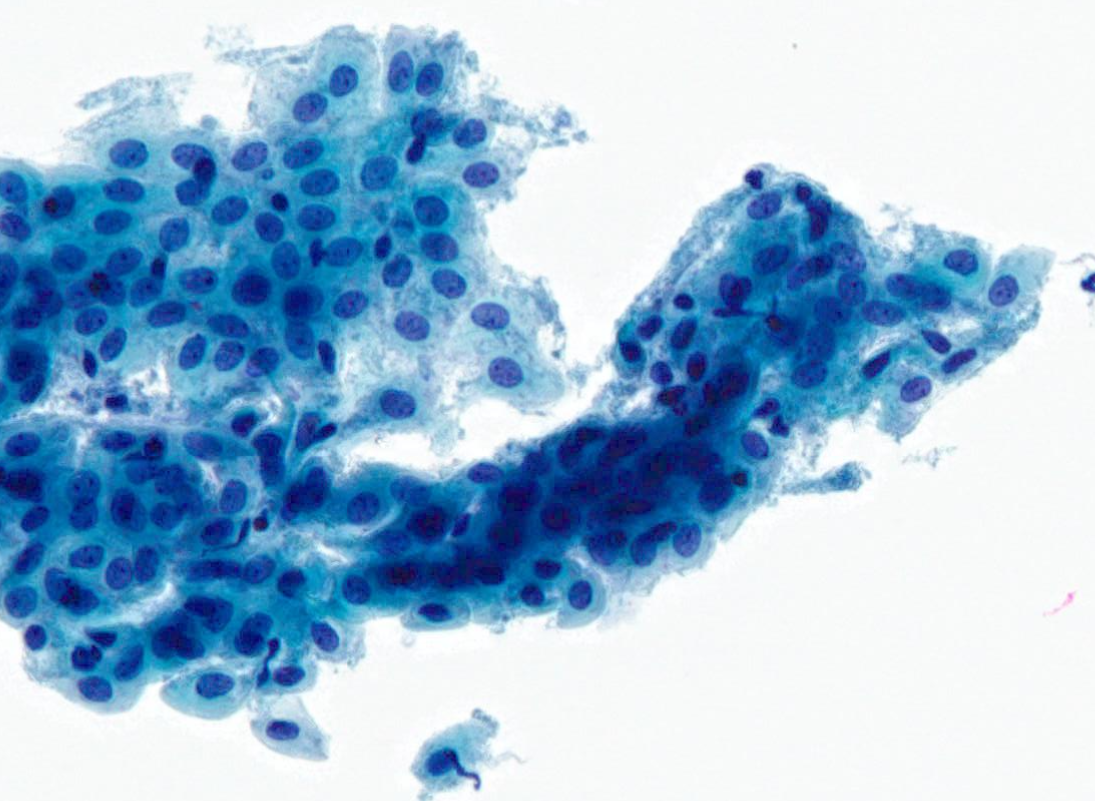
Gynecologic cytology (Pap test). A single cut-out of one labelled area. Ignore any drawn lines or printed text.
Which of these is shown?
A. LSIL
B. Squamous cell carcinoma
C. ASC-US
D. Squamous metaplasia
D. Squamous metaplasia